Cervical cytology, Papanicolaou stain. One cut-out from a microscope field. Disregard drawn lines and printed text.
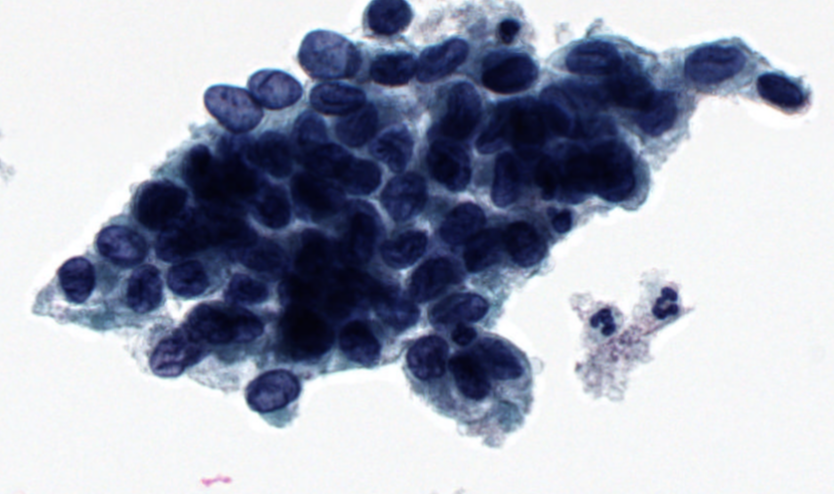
Interpretation: endometrial cells.